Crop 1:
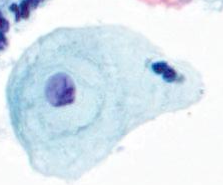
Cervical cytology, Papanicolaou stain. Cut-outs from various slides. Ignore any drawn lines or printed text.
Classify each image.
The finding here is intermediate squamous cell(s).
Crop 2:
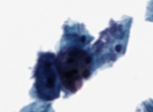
Seen here: Gardnerella vaginalis (category: organism).
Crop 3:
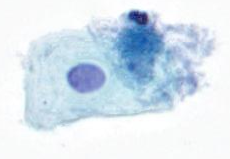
Read as atypical squamous cells of undetermined significance (ASC-US).
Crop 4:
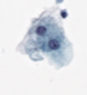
Interpretation: intermediate squamous cell(s).
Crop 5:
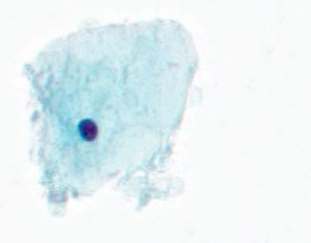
Superficial squamous cell(s). Category: normal cellular component.